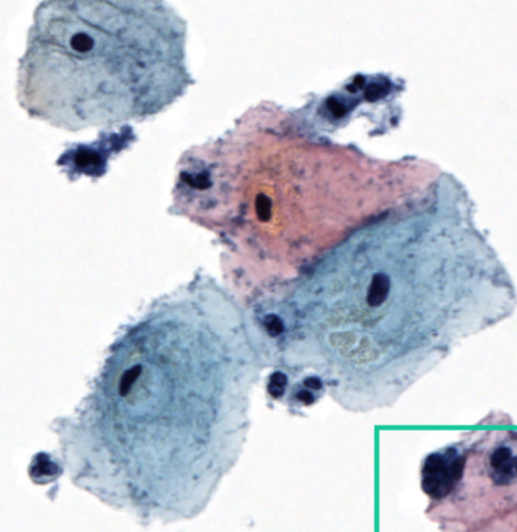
Cervical cytology, Papanicolaou stain.
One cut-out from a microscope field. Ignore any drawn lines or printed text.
Shift in flora suggestive of bacterial vaginosis. Category: organism.